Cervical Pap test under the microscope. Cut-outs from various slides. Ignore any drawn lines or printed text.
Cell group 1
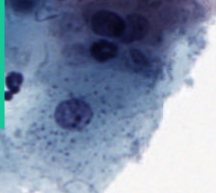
The finding here is intermediate squamous cell(s).
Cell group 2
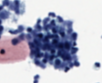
This shows polymorphonuclear neutrophil(s).
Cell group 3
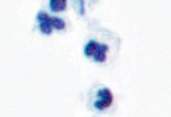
Polymorphonuclear neutrophil(s).
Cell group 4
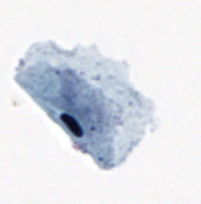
Intermediate squamous cell(s). Category: normal cellular component.
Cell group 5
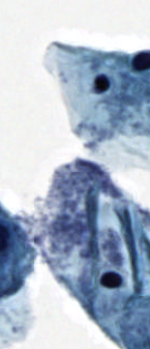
Superficial squamous cell(s).
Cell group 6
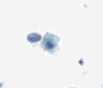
Read as Trichomonas vaginalis.
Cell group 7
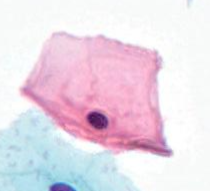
Superficial squamous cell(s). Category: normal cellular component.
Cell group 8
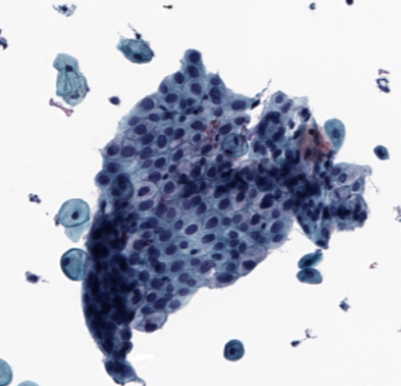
The finding here is endocervical cell(s).